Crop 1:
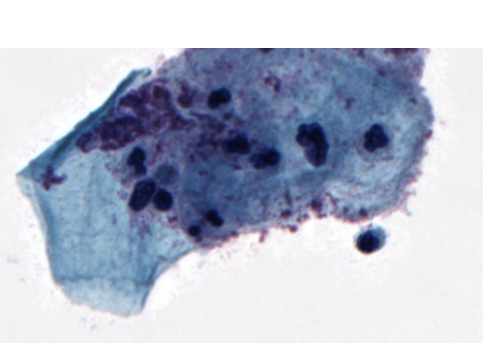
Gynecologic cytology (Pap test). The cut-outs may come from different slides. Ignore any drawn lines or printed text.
Intermediate squamous cell(s).
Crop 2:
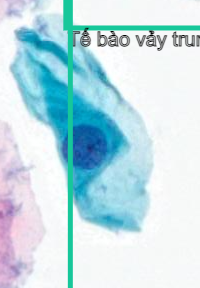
Read as intermediate squamous cell(s).
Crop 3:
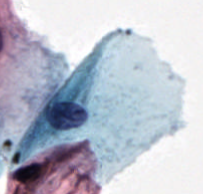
Interpretation: intermediate squamous cell(s).
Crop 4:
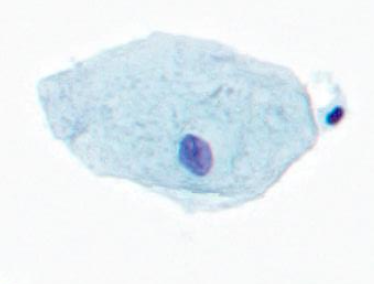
Read as intermediate squamous cell(s).
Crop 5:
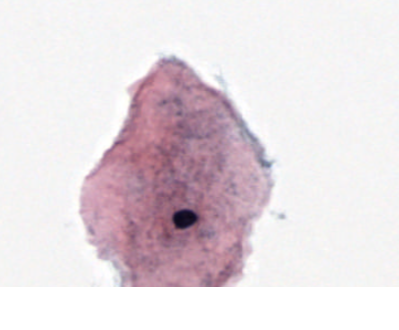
Shift in flora suggestive of bacterial vaginosis.